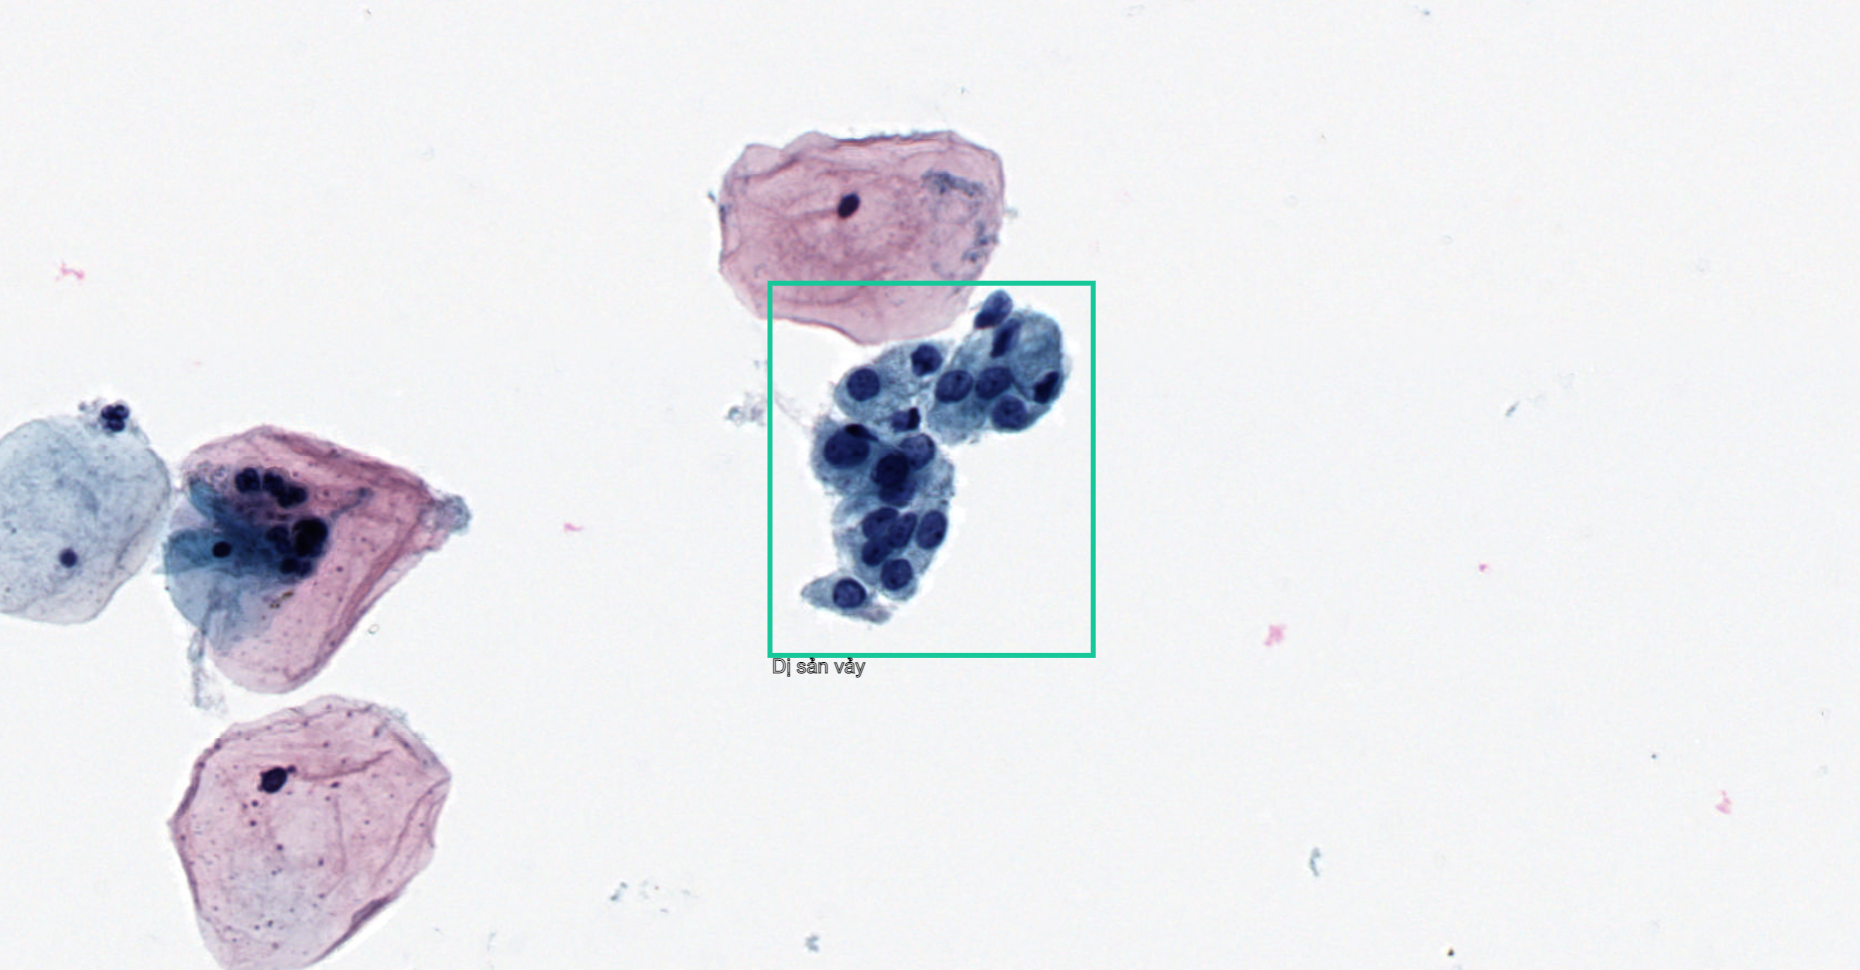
Cervical cytology, Papanicolaou stain.
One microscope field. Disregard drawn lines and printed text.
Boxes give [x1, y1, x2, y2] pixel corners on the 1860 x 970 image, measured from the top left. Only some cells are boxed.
- [0, 370, 183, 646]: superficial squamous cell(s)
- [131, 709, 518, 956]: superficial squamous cell(s)
- [770, 283, 1093, 655]: endocervical glandular cell(s)